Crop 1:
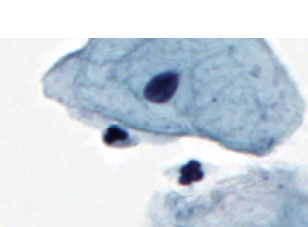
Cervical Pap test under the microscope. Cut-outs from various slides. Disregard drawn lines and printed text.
The finding here is intermediate squamous cell(s).
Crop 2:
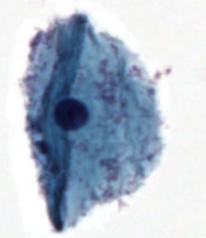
Interpretation: intermediate squamous cell(s).
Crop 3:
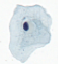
Read as superficial squamous cell(s).